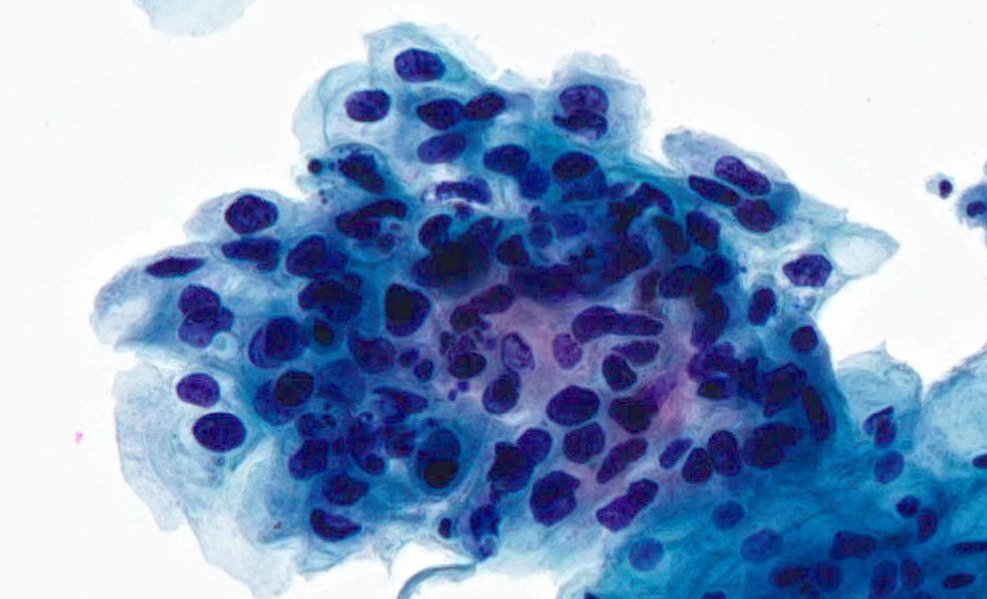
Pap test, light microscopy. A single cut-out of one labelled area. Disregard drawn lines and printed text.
Finding: HSIL
Category: epithelial cell abnormality, squamous